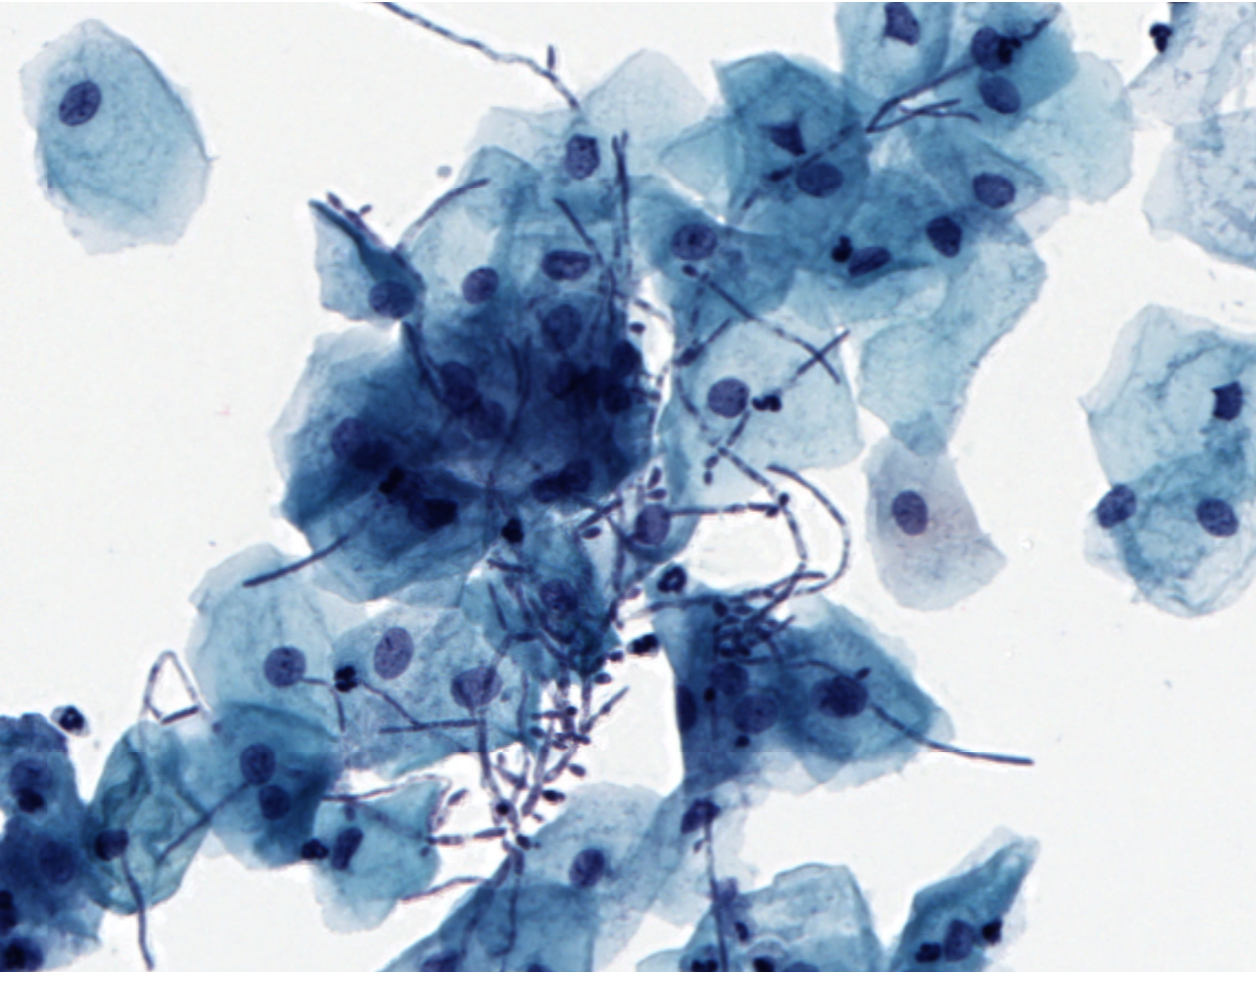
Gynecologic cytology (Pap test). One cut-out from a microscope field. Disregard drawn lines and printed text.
{"finding": "Candida spp.", "category": "organism"}